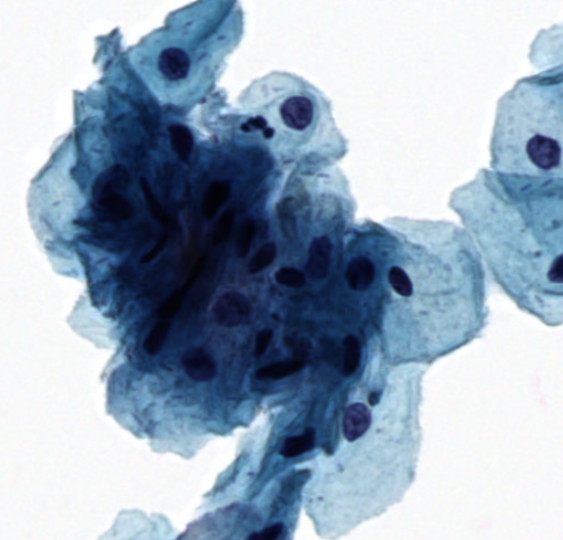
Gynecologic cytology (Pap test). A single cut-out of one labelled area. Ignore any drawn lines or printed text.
Finding: intermediate squamous cell(s)
Category: normal cellular component